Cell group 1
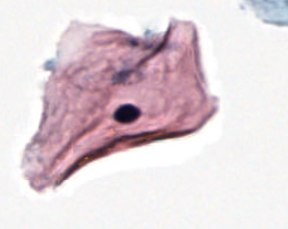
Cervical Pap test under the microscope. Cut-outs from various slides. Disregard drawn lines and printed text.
Interpretation: superficial squamous cell(s).
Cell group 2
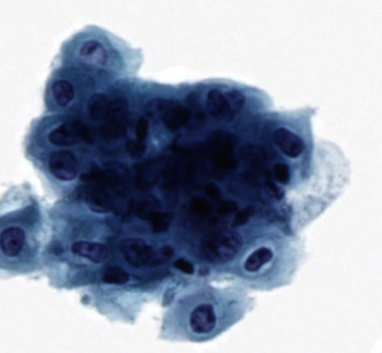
The finding here is squamous cell(s) with repair.
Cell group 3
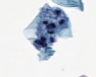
Polymorphonuclear neutrophil(s).
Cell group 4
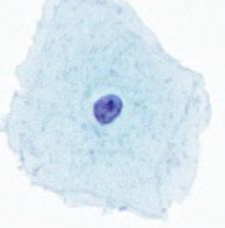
Interpretation: intermediate squamous cell(s).
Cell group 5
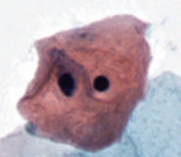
Interpretation: superficial squamous cell(s).
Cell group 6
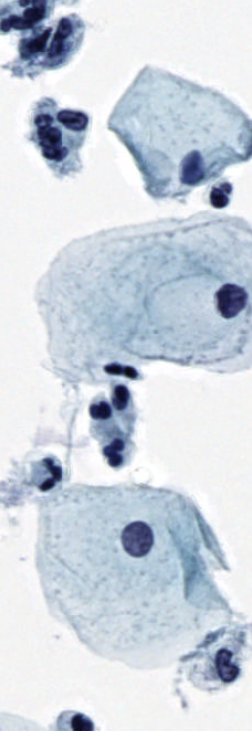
This shows intermediate squamous cell(s).
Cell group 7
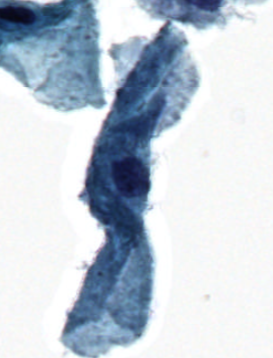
This shows intermediate squamous cell(s).
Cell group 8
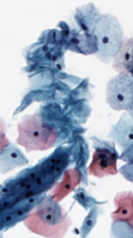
Read as Candida spp.